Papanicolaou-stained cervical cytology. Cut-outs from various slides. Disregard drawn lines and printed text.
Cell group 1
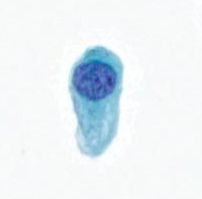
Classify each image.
Seen here: squamous metaplasia (category: non-neoplastic finding).
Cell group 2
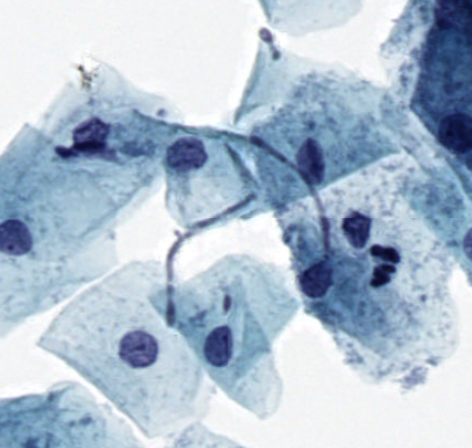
Read as fungal organisms morphologically consistent with Candida spp.
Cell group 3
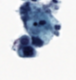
The finding here is atypical squamous cells, cannot exclude HSIL (ASC-H).
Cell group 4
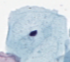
Superficial squamous cell(s).
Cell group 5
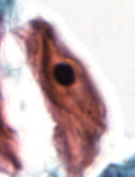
Interpretation: superficial squamous cell(s).